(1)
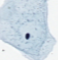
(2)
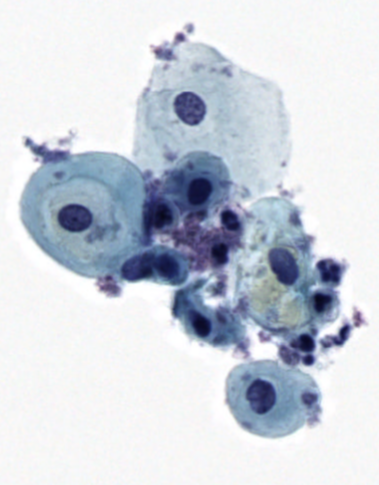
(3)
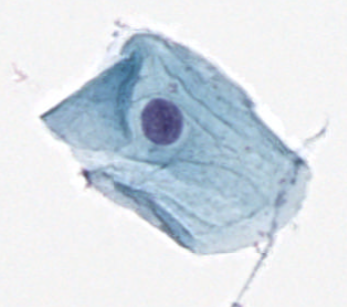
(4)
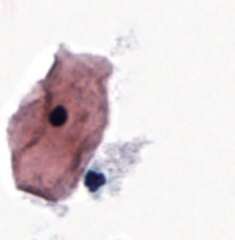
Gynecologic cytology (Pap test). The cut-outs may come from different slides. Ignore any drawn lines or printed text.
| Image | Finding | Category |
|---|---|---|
| 1 | superficial squamous cell(s) | normal cellular component |
| 2 | parabasal cell(s) | normal cellular component |
| 3 | intermediate squamous cell(s) | normal cellular component |
| 4 | superficial squamous cell(s) | normal cellular component |